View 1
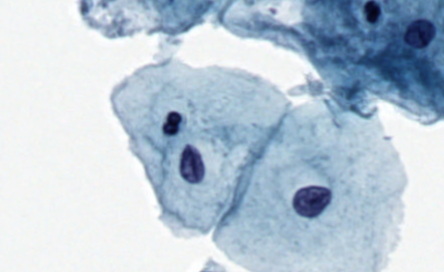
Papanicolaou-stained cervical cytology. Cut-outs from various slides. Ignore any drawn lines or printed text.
Intermediate squamous cell(s).
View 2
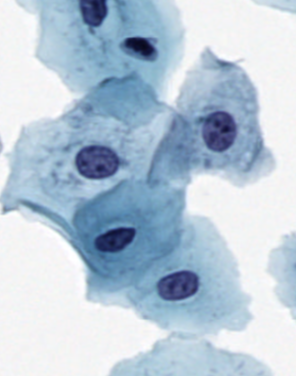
The finding here is intermediate squamous cell(s).
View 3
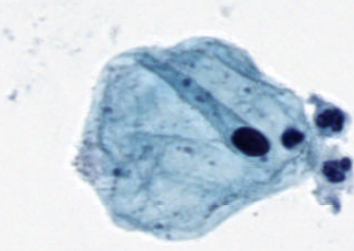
This shows superficial squamous cell(s).
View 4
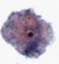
Interpretation: Gardnerella vaginalis.
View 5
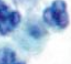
Read as Trichomonas vaginalis.